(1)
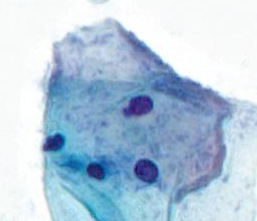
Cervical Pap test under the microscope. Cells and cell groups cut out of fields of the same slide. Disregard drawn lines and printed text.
{"finding": "intermediate squamous cell(s)", "category": "normal cellular component"}
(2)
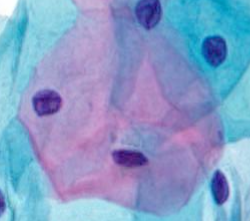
{"finding": "superficial squamous cell(s)", "category": "normal cellular component"}